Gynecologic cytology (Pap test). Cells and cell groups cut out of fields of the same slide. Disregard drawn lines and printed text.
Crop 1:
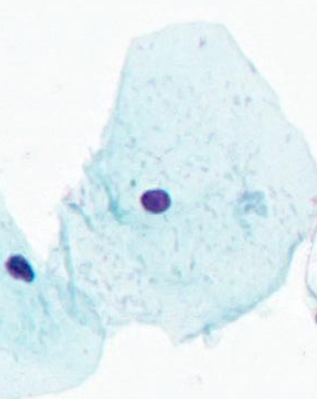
Finding: superficial squamous cell(s)
Category: normal cellular component
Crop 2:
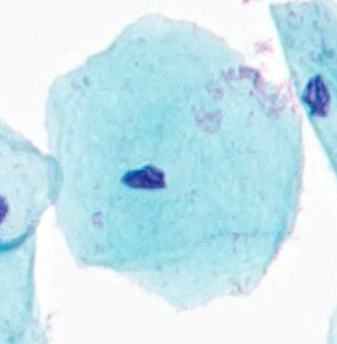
Finding: superficial squamous cell(s)
Category: normal cellular component
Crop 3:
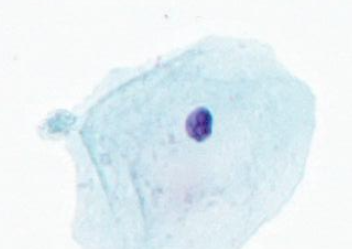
Finding: superficial squamous cell(s)
Category: normal cellular component